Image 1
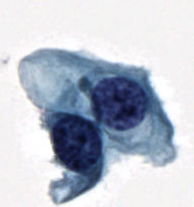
Cervical Pap test under the microscope.
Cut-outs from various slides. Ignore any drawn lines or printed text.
Interpretation: LSIL.
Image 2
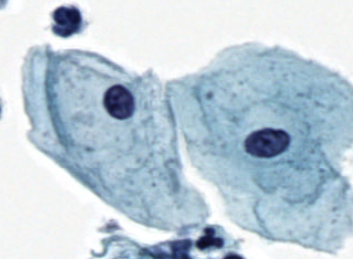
Seen here: intermediate squamous cell(s) (category: normal cellular component).
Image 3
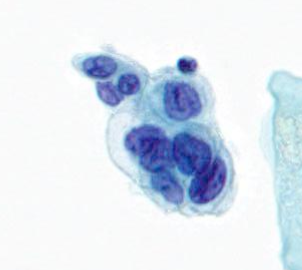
Seen here: HSIL (category: epithelial cell abnormality, squamous).
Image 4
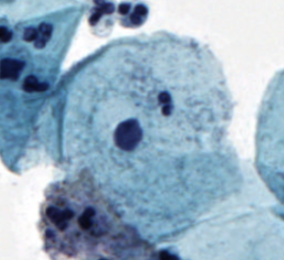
Read as intermediate squamous cell(s).
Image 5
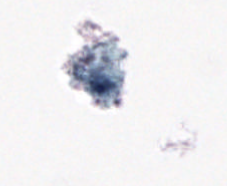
Trichomonas vaginalis. Category: organism.
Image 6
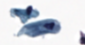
Seen here: squamous metaplasia (category: non-neoplastic finding).